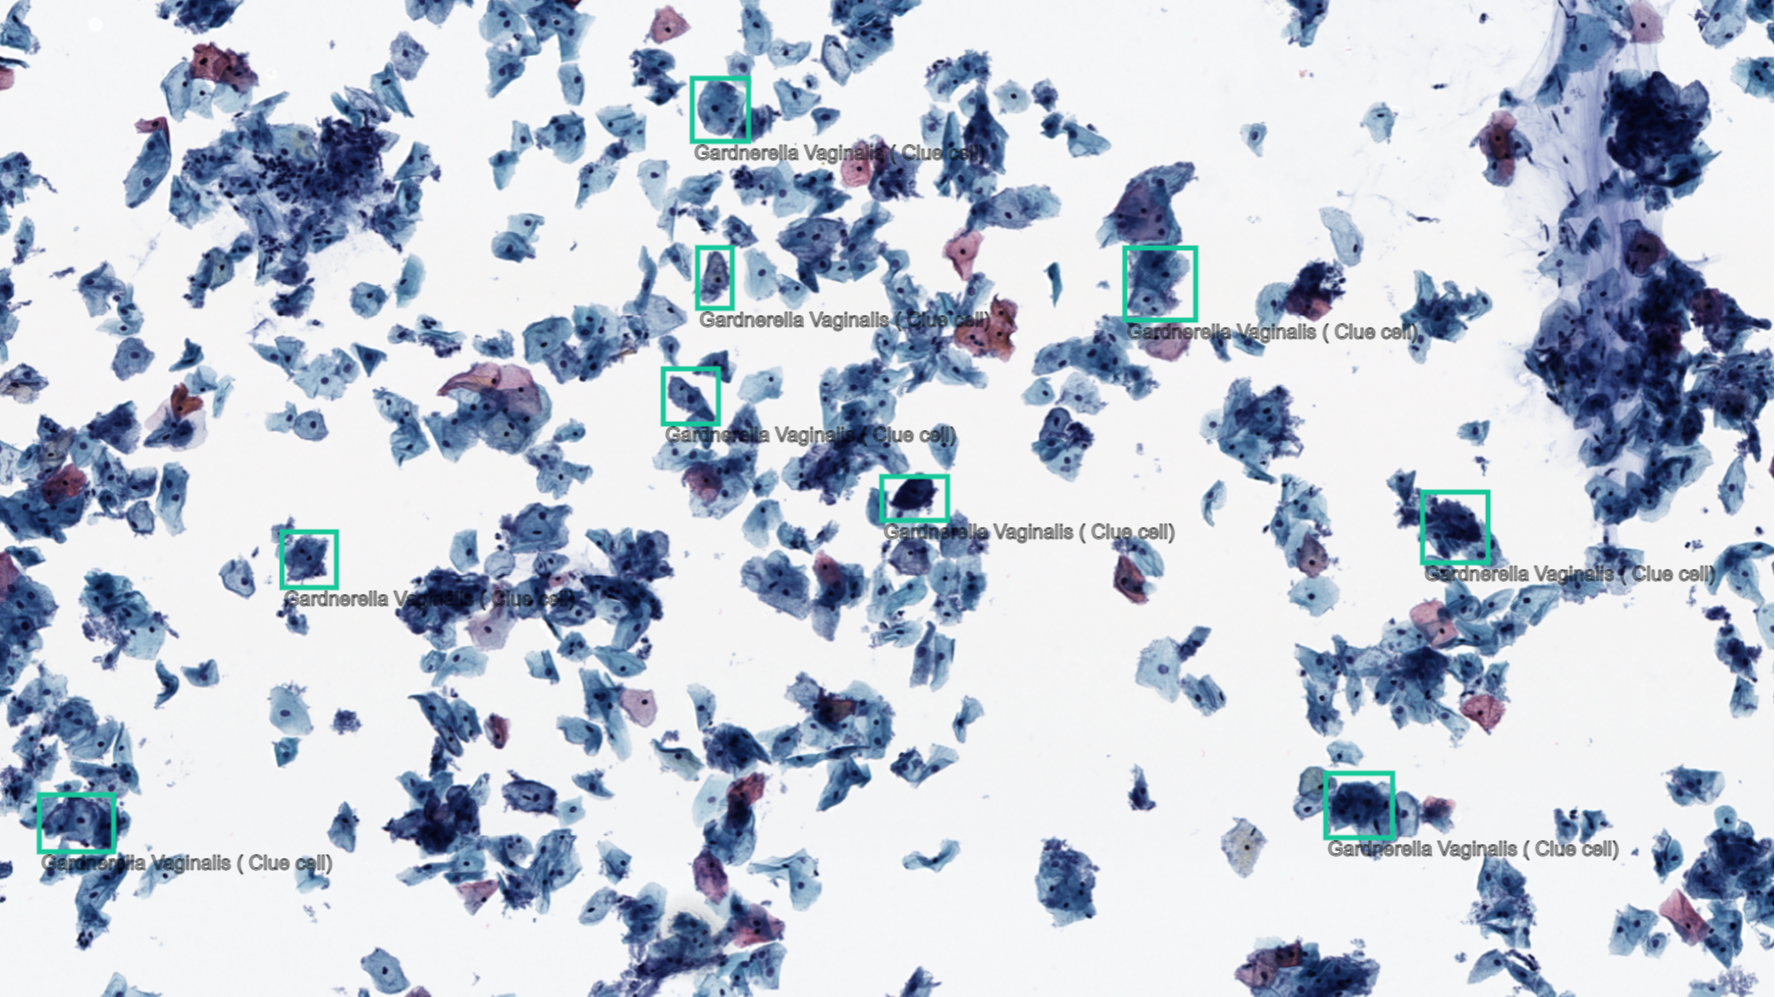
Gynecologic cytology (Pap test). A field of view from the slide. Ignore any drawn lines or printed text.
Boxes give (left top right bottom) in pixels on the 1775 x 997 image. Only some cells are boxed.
Gardnerella vaginalis at (40 795 114 852)
Gardnerella vaginalis at (283 532 337 588)
Gardnerella vaginalis at (664 369 719 424)
Gardnerella vaginalis at (693 79 749 142)
Gardnerella vaginalis at (698 248 733 309)
Gardnerella vaginalis at (882 477 948 521)
Gardnerella vaginalis at (1125 248 1196 321)
Gardnerella vaginalis at (1326 774 1393 838)
Gardnerella vaginalis at (1423 493 1489 563)